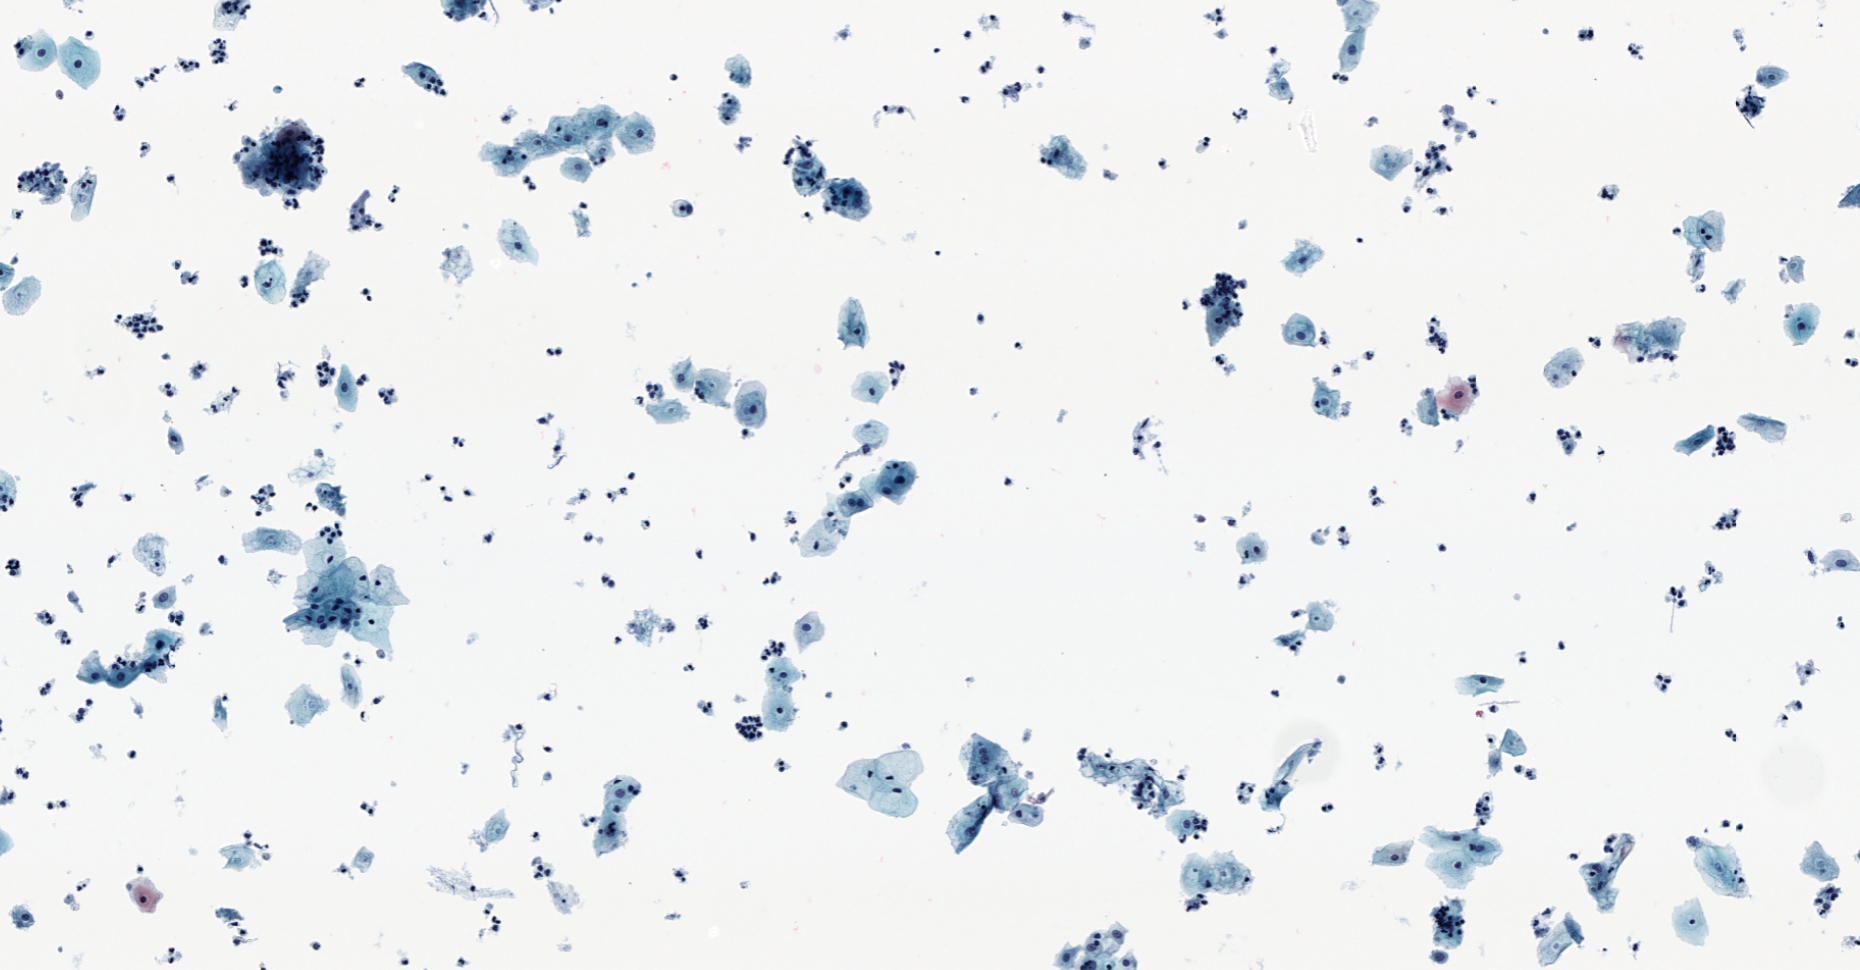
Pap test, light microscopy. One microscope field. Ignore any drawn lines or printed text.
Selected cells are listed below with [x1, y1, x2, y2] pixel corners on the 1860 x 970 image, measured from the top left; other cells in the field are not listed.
Squamous metaplasia at [552, 146, 604, 198]
Squamous cell(s) with repair at [863, 443, 933, 516]
Squamous metaplasia at [1249, 298, 1342, 365]
Squamous metaplasia at [1733, 53, 1805, 94]